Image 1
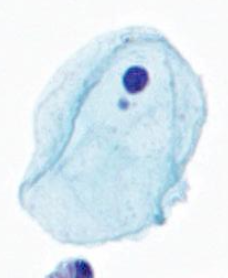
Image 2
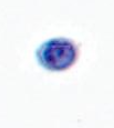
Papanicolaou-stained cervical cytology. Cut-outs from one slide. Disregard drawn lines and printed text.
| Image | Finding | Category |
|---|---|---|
| 1 | superficial squamous cell(s) | normal cellular component |
| 2 | lymphocyte(s) | - |